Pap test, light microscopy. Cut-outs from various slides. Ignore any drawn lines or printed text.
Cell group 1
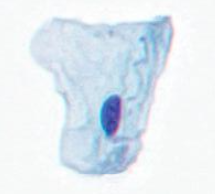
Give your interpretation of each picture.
Seen here: intermediate squamous cell(s) (category: normal cellular component).
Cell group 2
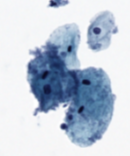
Read as Gardnerella vaginalis (shift in flora suggestive of bacterial vaginosis).
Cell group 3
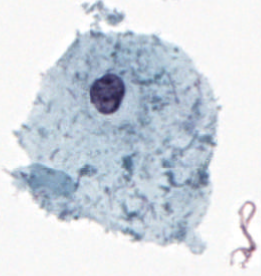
Intermediate squamous cell(s).
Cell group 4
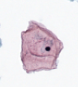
This shows superficial squamous cell(s).
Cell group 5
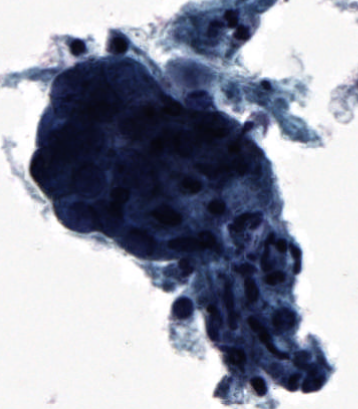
Endometrial cells.
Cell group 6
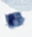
Endocervical cell(s).
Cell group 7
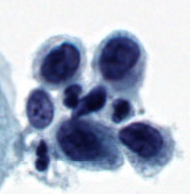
High-grade squamous intraepithelial lesion (HSIL). Category: epithelial cell abnormality, squamous.
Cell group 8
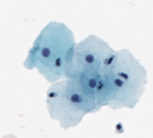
Seen here: intermediate squamous cell(s) (category: normal cellular component).